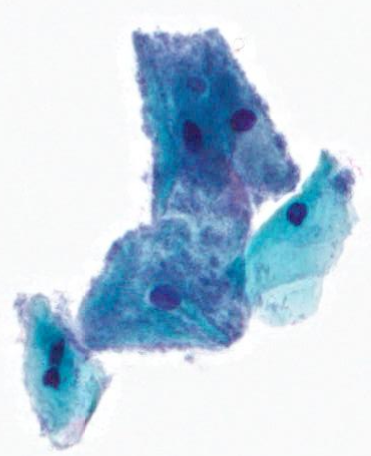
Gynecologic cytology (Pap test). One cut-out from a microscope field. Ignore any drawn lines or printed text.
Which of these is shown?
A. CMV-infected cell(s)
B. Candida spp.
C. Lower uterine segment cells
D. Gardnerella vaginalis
D. Gardnerella vaginalis